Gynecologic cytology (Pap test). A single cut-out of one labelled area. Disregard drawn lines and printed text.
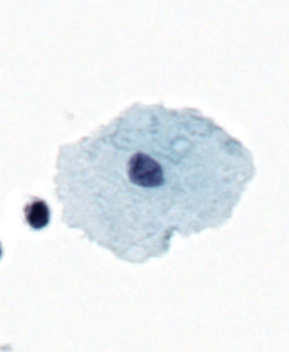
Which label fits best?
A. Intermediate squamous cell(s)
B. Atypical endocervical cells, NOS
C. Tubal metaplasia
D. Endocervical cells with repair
A. Intermediate squamous cell(s)